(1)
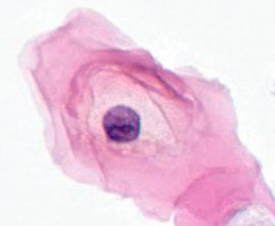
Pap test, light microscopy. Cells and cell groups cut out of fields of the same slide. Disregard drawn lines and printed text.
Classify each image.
ASC-US. Category: epithelial cell abnormality, squamous.
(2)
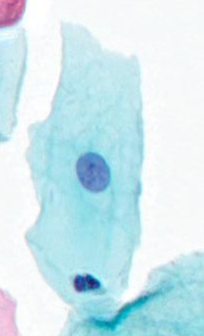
This shows intermediate squamous cell(s).
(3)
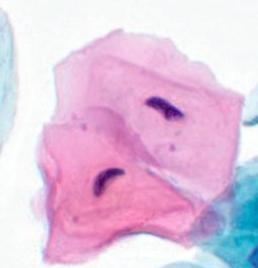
Read as superficial squamous cell(s).
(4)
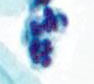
The finding here is neutrophil(s).
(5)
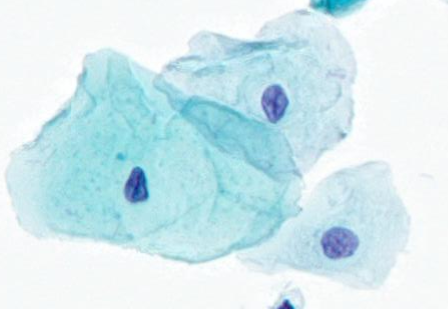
Intermediate squamous cell(s). Category: normal cellular component.